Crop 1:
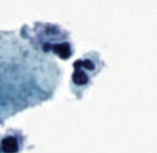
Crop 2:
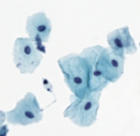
Pap test, light microscopy.
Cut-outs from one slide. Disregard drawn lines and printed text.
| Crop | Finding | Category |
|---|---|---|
| 1 | polymorphonuclear neutrophil(s) | - |
| 2 | intermediate squamous cell(s) | normal cellular component |